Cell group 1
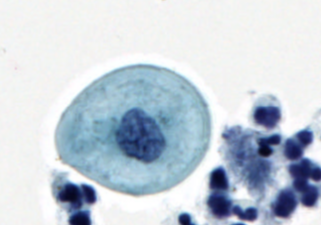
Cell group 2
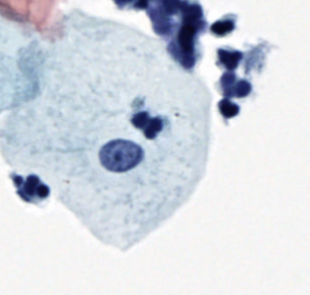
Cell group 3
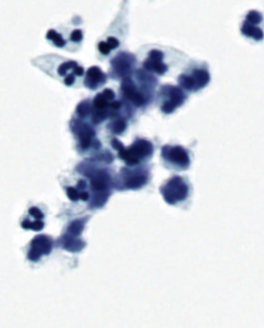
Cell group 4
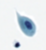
Gynecologic cytology (Pap test).
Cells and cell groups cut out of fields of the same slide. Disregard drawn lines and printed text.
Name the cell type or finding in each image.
Cell group 1: parabasal cell(s)
Cell group 2: intermediate squamous cell(s)
Cell group 3: neutrophil(s)
Cell group 4: squamous metaplasia